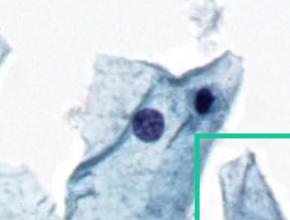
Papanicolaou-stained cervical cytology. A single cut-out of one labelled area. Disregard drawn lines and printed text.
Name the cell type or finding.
The finding here is intermediate squamous cell(s).